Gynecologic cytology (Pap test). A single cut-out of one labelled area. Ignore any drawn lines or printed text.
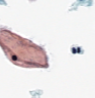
{"finding": "superficial squamous cell(s)", "category": "normal cellular component"}